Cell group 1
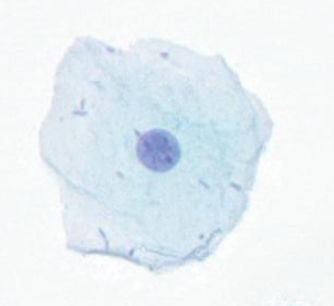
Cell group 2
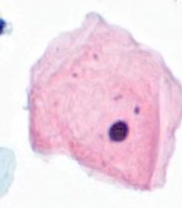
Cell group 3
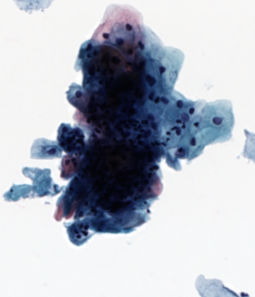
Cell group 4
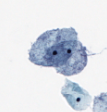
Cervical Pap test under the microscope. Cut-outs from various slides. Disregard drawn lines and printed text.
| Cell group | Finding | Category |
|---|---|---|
| 1 | intermediate squamous cell(s) | normal cellular component |
| 2 | superficial squamous cell(s) | normal cellular component |
| 3 | ASC-US | epithelial cell abnormality, squamous |
| 4 | Gardnerella vaginalis (shift in flora suggestive of bacterial vaginosis) | organism |